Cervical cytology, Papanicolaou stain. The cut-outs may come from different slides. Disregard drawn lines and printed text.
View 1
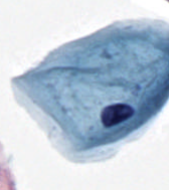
This shows intermediate squamous cell(s).
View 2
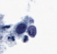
The finding here is HSIL.
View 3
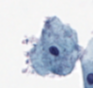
The finding here is Gardnerella vaginalis (shift in flora suggestive of bacterial vaginosis).
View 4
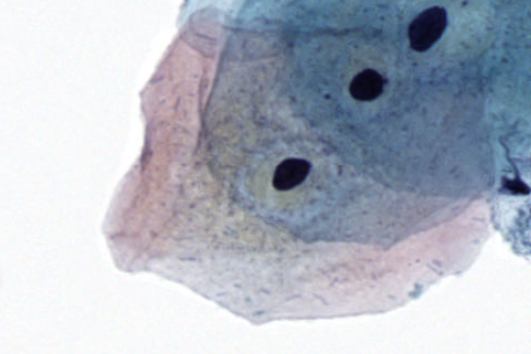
Read as superficial squamous cell(s).
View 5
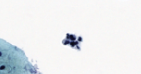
This shows polymorphonuclear neutrophil(s).